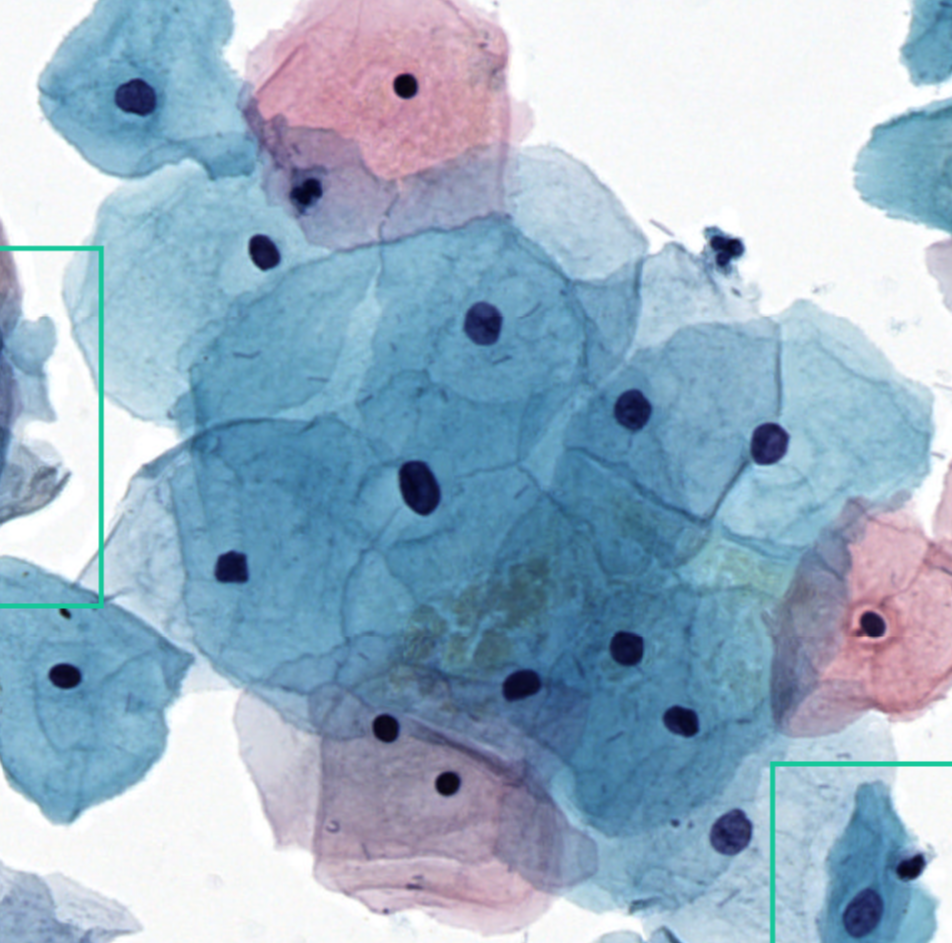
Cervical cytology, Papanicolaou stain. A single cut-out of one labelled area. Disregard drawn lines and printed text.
Seen here: intermediate squamous cell(s) (category: normal cellular component).